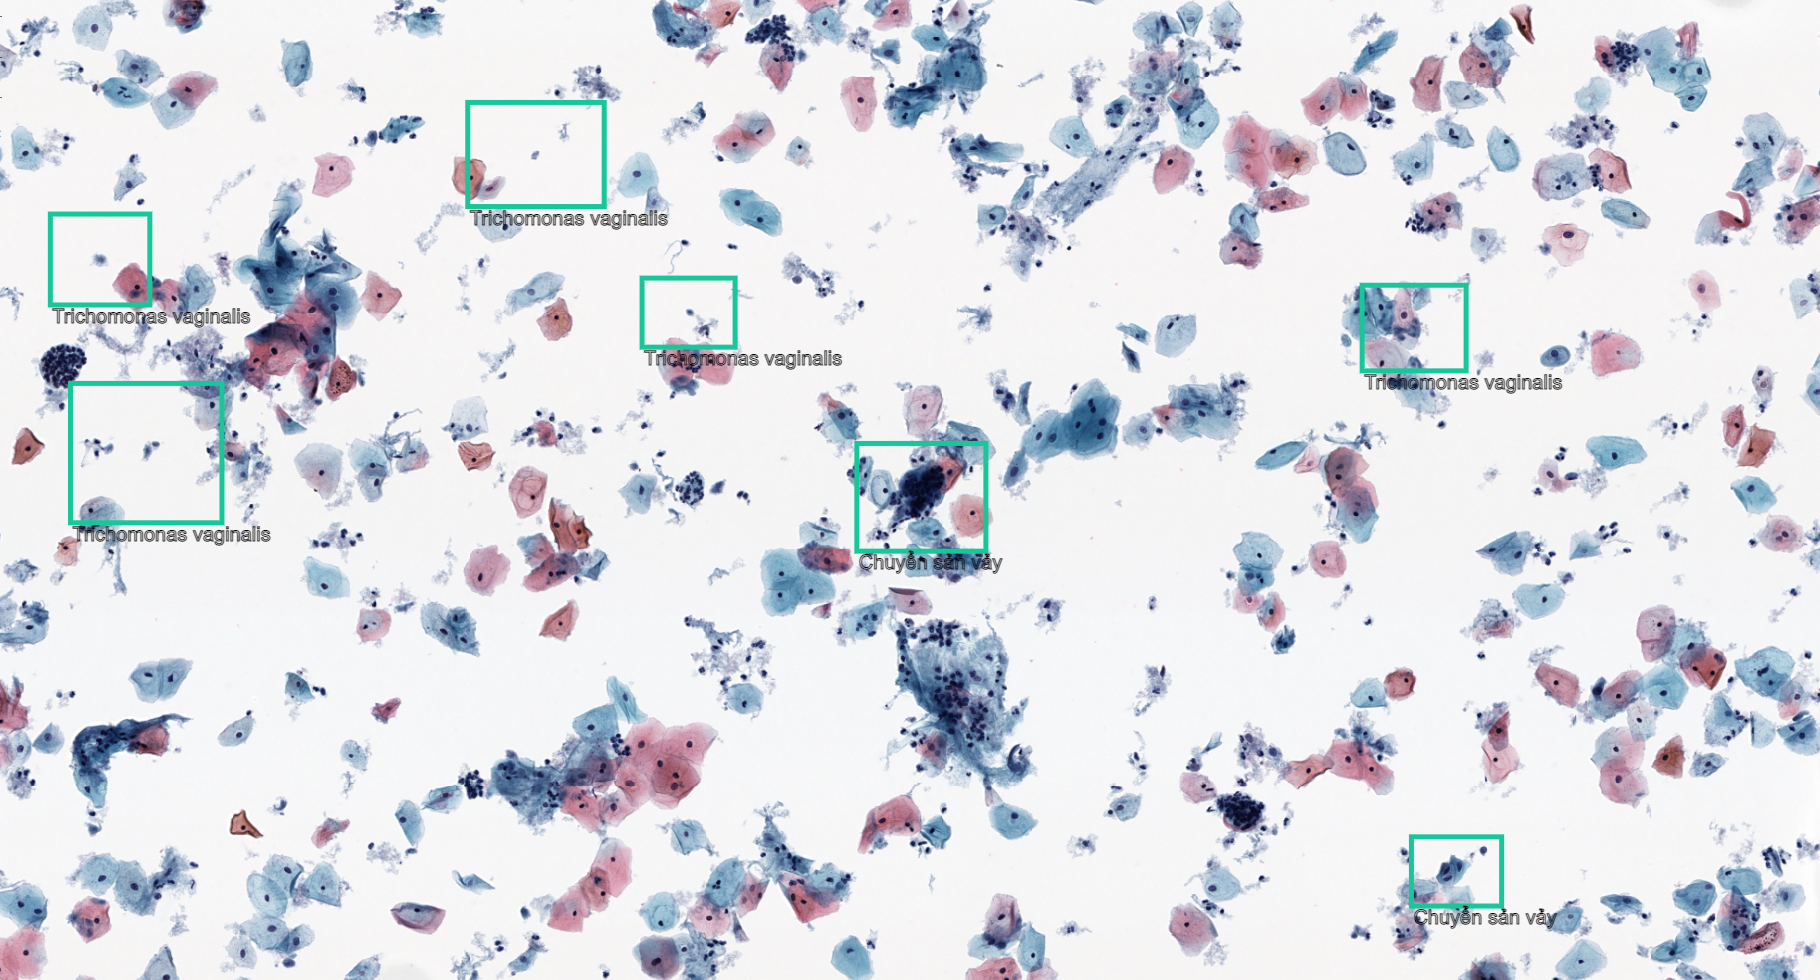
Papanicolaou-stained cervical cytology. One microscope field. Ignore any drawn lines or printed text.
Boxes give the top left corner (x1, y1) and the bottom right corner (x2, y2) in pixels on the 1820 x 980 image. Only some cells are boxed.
- x1=50, y1=214, x2=150, y2=305: Trichomonas vaginalis
- x1=70, y1=383, x2=222, y2=523: Trichomonas vaginalis
- x1=373, y1=584, x2=440, y2=632: Trichomonas vaginalis
- x1=468, y1=102, x2=604, y2=207: Trichomonas vaginalis
- x1=642, y1=278, x2=735, y2=347: Trichomonas vaginalis
- x1=1362, y1=285, x2=1466, y2=371: Trichomonas vaginalis